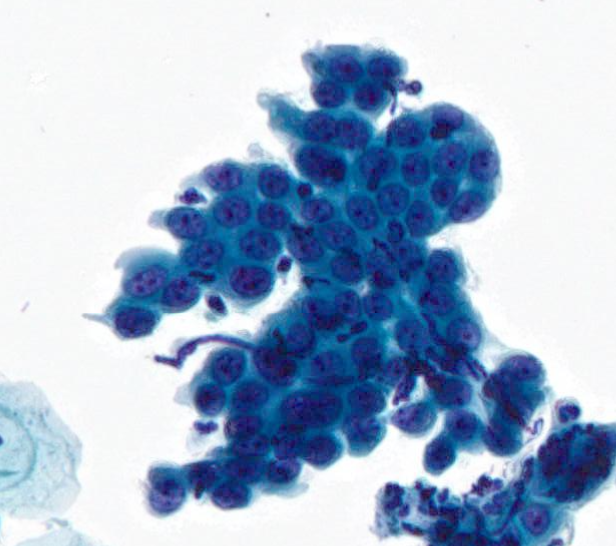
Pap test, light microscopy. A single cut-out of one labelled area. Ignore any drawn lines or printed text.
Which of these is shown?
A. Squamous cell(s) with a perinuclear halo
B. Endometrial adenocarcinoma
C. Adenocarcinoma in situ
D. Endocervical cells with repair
D. Endocervical cells with repair